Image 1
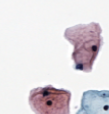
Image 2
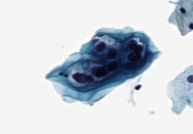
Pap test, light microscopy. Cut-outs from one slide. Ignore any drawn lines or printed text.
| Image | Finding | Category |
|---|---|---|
| 1 | superficial squamous cell(s) | normal cellular component |
| 2 | LSIL | epithelial cell abnormality, squamous |